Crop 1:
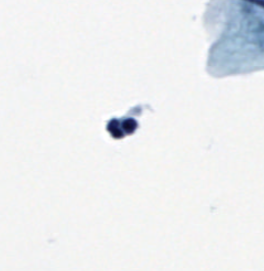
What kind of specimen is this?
Cervical Pap test under the microscope.
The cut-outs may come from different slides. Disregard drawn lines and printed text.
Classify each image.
Interpretation: polymorphonuclear neutrophil(s).
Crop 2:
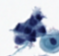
Interpretation: squamous metaplasia.
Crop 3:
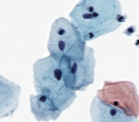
Read as intermediate squamous cell(s).
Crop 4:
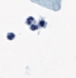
The finding here is polymorphonuclear neutrophil(s).